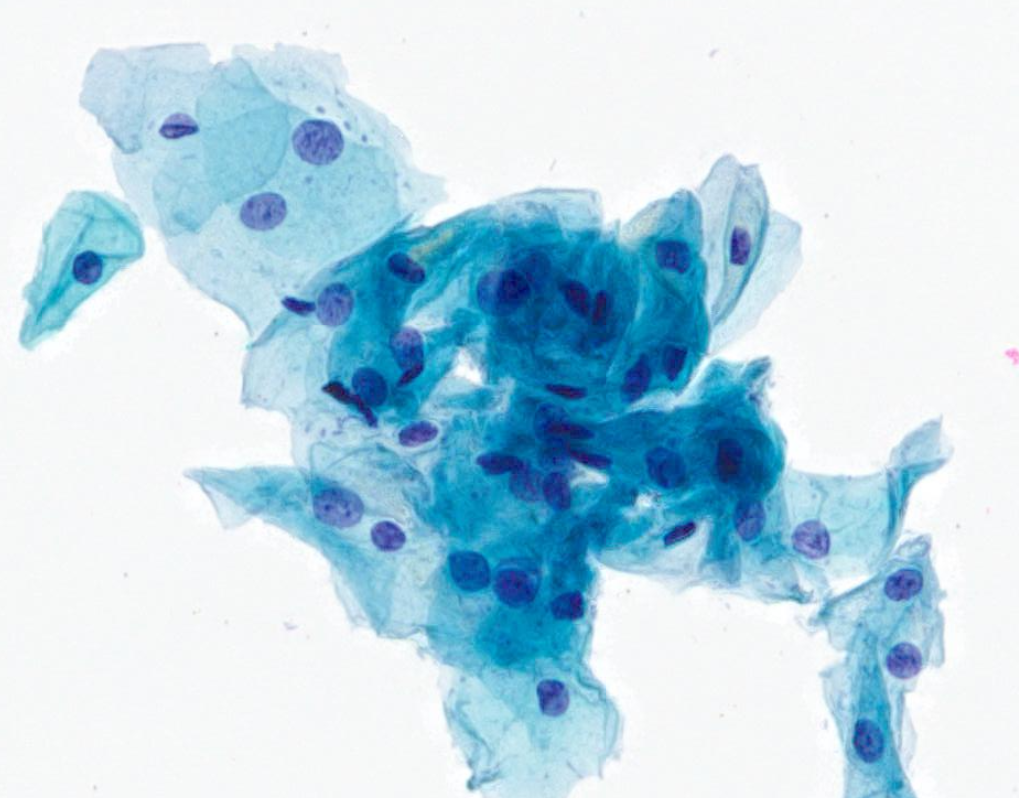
Cervical Pap test under the microscope.
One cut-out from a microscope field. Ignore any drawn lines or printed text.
Finding: intermediate squamous cell(s)
Category: normal cellular component